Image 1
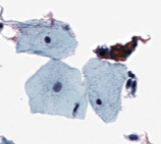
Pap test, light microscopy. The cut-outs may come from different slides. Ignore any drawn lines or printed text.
Read as intermediate squamous cell(s).
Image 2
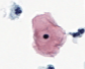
Superficial squamous cell(s). Category: normal cellular component.
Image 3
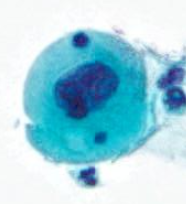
Seen here: atypical squamous cells, cannot exclude HSIL (ASC-H) (category: epithelial cell abnormality, squamous).
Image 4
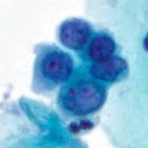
Seen here: squamous metaplasia (category: non-neoplastic finding).
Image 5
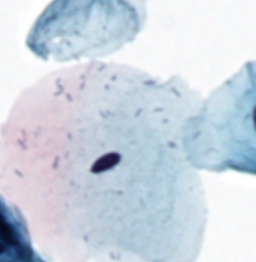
Seen here: superficial squamous cell(s) (category: normal cellular component).
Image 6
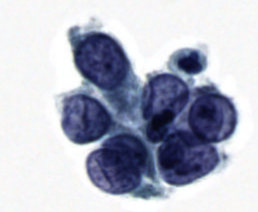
Interpretation: endometrial cells.
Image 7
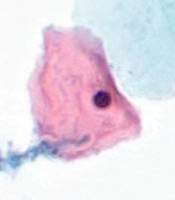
Seen here: superficial squamous cell(s) (category: normal cellular component).
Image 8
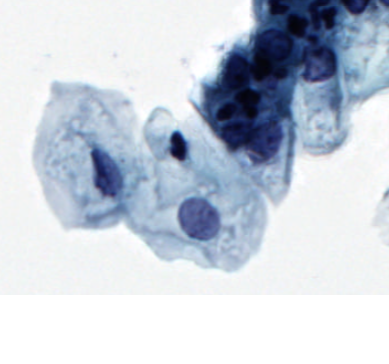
This shows intermediate squamous cell(s).